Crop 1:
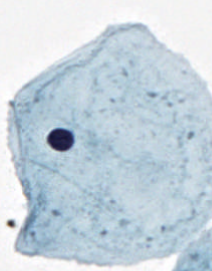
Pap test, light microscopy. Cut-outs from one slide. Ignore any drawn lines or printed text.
This shows superficial squamous cell(s).
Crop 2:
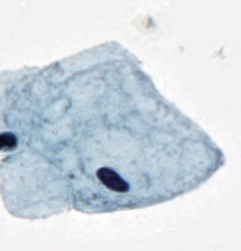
This shows superficial squamous cell(s).
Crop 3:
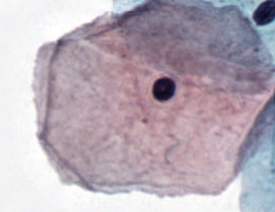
Interpretation: superficial squamous cell(s).
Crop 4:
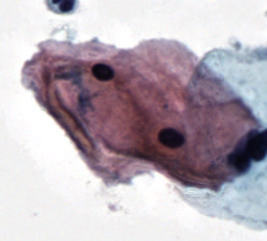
Read as superficial squamous cell(s).
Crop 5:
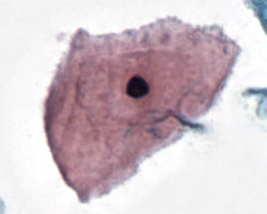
Read as superficial squamous cell(s).